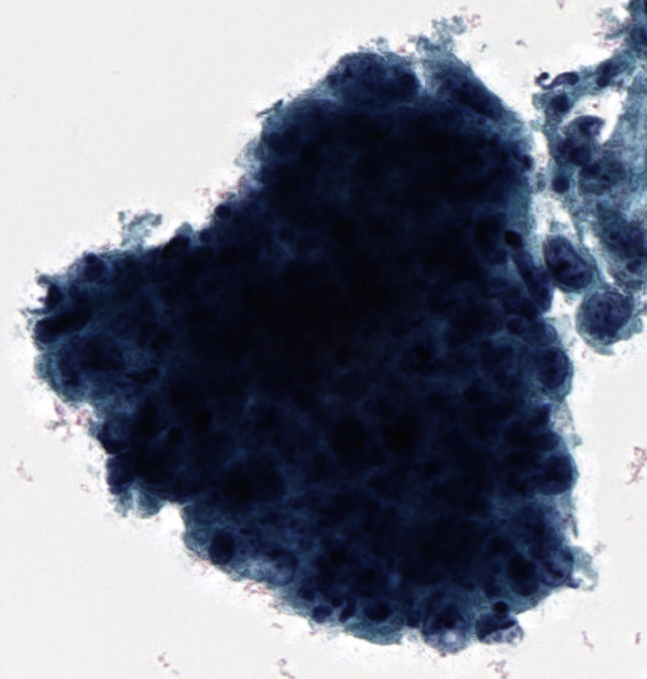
Papanicolaou-stained cervical cytology.
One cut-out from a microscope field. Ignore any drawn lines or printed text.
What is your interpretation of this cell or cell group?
HSIL.